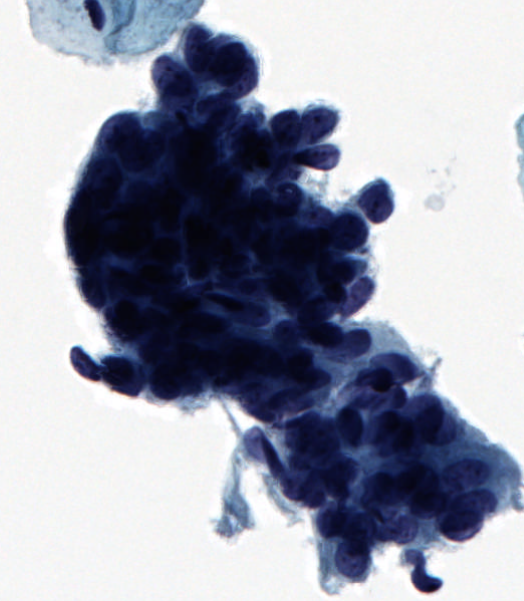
Papanicolaou-stained cervical cytology.
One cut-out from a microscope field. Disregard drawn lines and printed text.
High-grade squamous intraepithelial lesion (HSIL). Category: epithelial cell abnormality, squamous.